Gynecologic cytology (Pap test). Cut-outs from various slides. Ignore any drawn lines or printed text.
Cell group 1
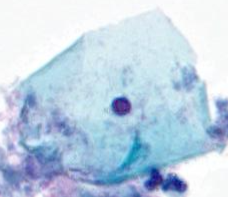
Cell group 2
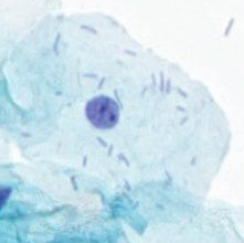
Cell group 1: superficial squamous cell(s)
Cell group 2: intermediate squamous cell(s)